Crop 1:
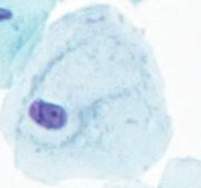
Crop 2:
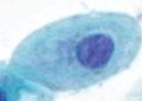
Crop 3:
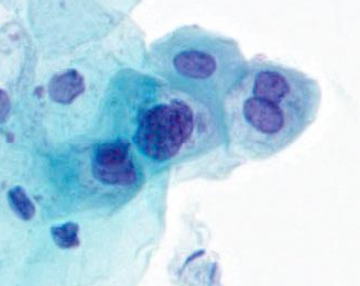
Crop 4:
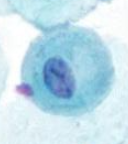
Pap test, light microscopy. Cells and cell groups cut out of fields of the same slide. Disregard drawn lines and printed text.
Crop 1: superficial squamous cell(s)
Crop 2: squamous metaplasia
Crop 3: ASC-H
Crop 4: squamous metaplasia